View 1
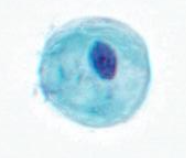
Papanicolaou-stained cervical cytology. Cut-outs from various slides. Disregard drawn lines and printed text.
{"finding": "squamous metaplasia", "category": "non-neoplastic finding"}
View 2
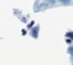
{"finding": "Trichomonas vaginalis", "category": "organism"}
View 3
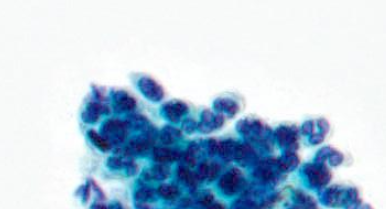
{"finding": "neutrophil(s)"}
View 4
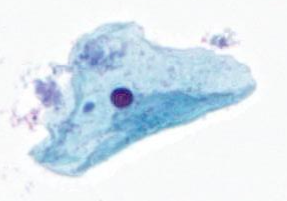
{"finding": "Gardnerella vaginalis", "category": "organism"}
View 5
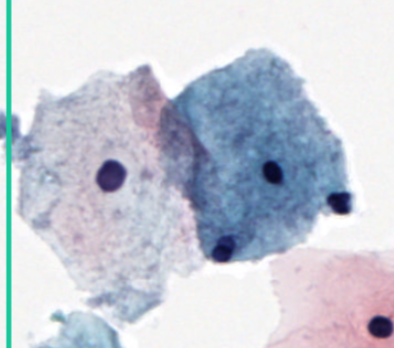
{"finding": "Gardnerella vaginalis", "category": "organism"}
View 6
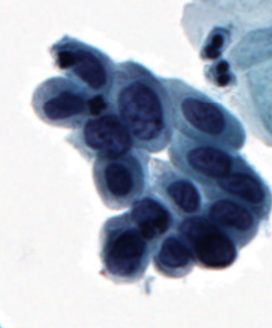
{"finding": "HSIL", "category": "epithelial cell abnormality, squamous"}